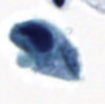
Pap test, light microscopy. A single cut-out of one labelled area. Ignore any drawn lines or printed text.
Seen here: ASC-H (category: epithelial cell abnormality, squamous).